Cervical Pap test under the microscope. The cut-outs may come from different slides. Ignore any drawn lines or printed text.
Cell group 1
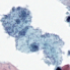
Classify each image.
Interpretation: Gardnerella vaginalis.
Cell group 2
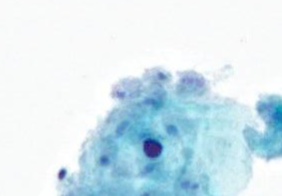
Interpretation: Trichomonas vaginalis.
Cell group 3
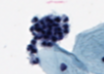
Endocervical cell(s).
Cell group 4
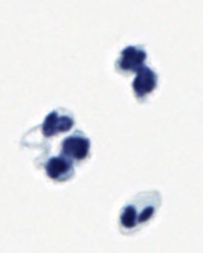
Polymorphonuclear neutrophil(s).
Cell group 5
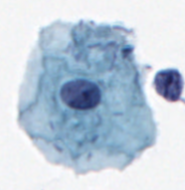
This shows parabasal cell(s).
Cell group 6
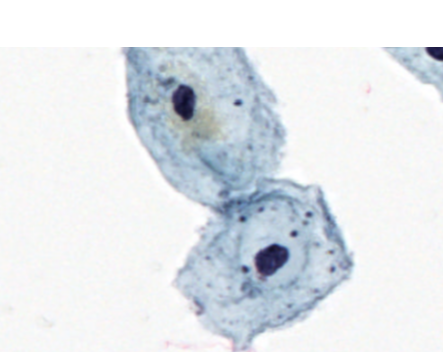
Seen here: intermediate squamous cell(s) (category: normal cellular component).
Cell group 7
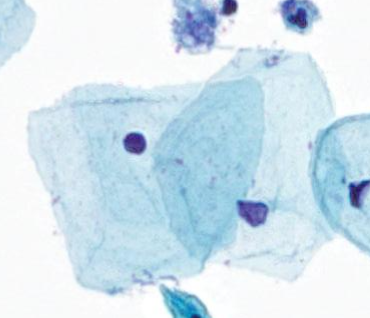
Intermediate squamous cell(s). Category: normal cellular component.
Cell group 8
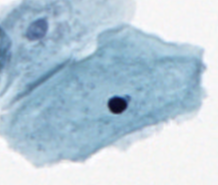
Superficial squamous cell(s). Category: normal cellular component.